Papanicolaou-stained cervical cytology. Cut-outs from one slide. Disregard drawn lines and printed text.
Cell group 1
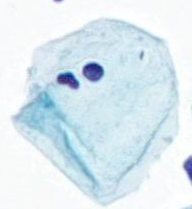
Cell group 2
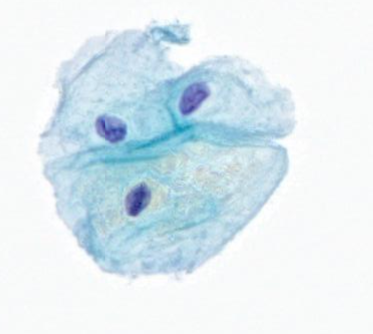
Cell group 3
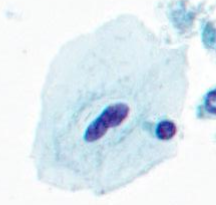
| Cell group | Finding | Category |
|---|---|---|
| 1 | intermediate squamous cell(s) | normal cellular component |
| 2 | intermediate squamous cell(s) | normal cellular component |
| 3 | atypical squamous cells of undetermined significance (ASC-US) | epithelial cell abnormality, squamous |